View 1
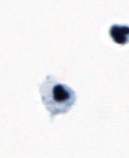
Cervical Pap test under the microscope.
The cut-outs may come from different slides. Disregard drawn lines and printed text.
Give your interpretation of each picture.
Read as neutrophil(s).
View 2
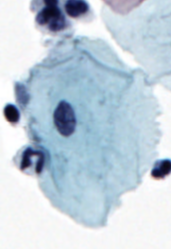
Interpretation: intermediate squamous cell(s).
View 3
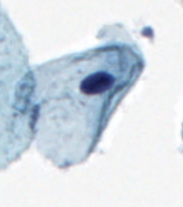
The finding here is intermediate squamous cell(s).
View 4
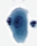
This shows squamous metaplasia.
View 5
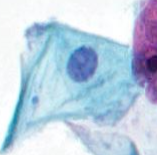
This shows intermediate squamous cell(s).